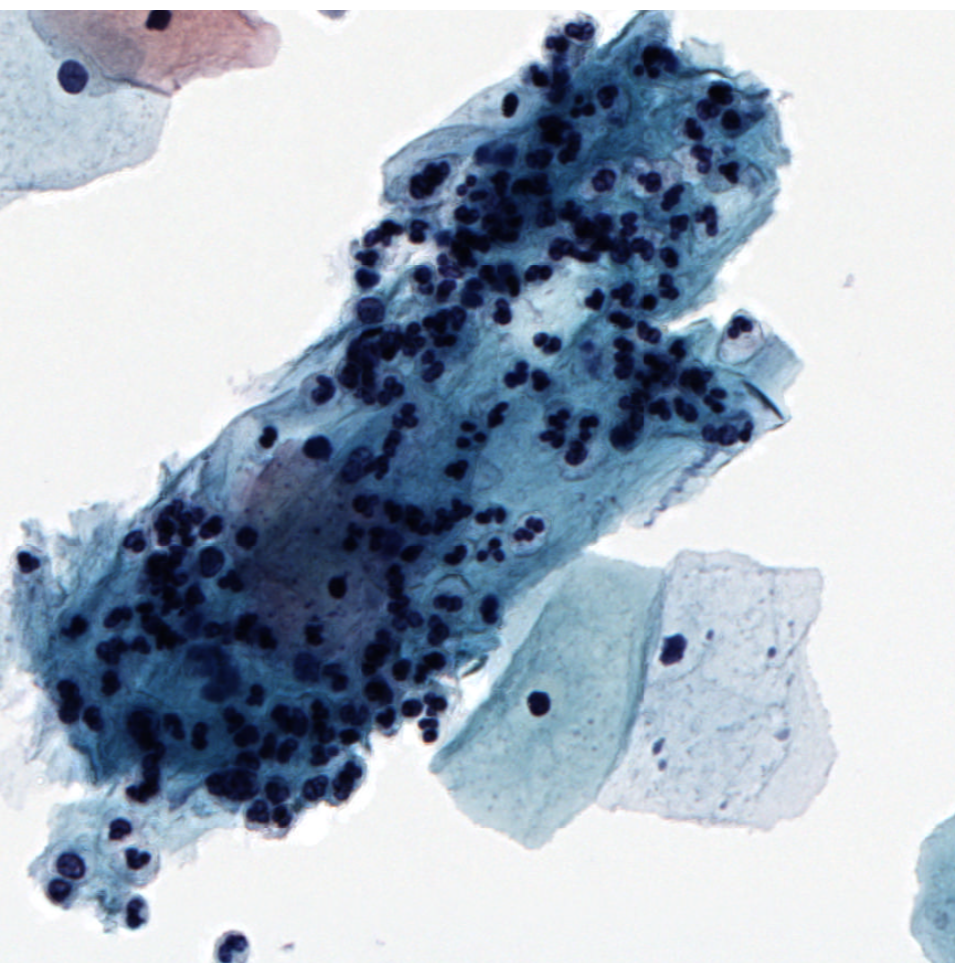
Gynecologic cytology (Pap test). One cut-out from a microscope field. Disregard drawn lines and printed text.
Interpretation: polymorphonuclear neutrophil(s).